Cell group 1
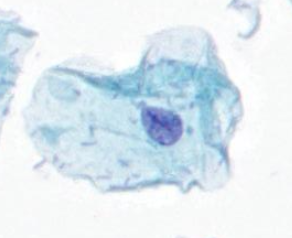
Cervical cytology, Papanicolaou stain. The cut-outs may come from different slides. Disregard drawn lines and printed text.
Intermediate squamous cell(s).
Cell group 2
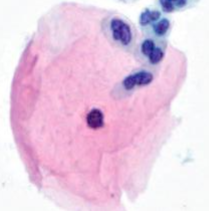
The finding here is superficial squamous cell(s).
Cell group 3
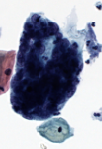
Interpretation: endometrial cells.
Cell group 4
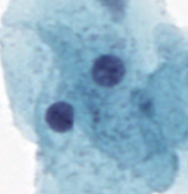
Interpretation: intermediate squamous cell(s).
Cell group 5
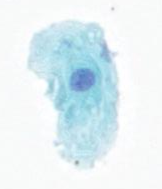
Intermediate squamous cell(s). Category: normal cellular component.